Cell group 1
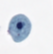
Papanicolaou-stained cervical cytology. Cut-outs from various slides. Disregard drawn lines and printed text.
Interpretation: squamous metaplasia.
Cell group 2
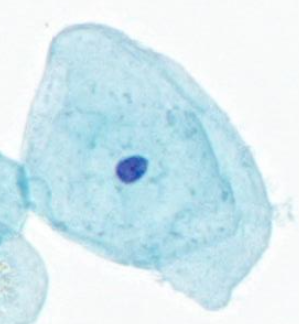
The finding here is superficial squamous cell(s).
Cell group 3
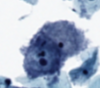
Interpretation: shift in flora suggestive of bacterial vaginosis.
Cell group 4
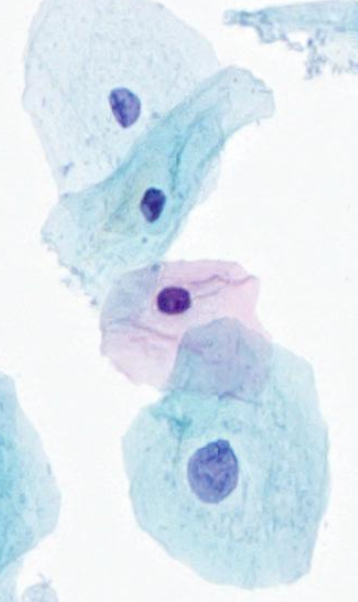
Interpretation: intermediate squamous cell(s).
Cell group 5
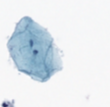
Seen here: superficial squamous cell(s) (category: normal cellular component).